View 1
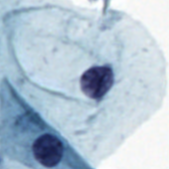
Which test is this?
Papanicolaou-stained cervical cytology.
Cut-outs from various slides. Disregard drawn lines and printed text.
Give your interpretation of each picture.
Interpretation: intermediate squamous cell(s).
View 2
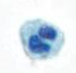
Interpretation: neutrophil(s).
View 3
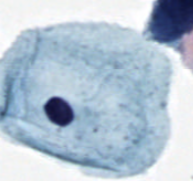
Seen here: intermediate squamous cell(s) (category: normal cellular component).
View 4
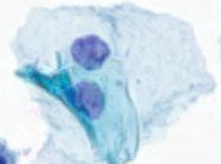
This shows intermediate squamous cell(s).
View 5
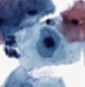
Intermediate squamous cell(s). Category: normal cellular component.
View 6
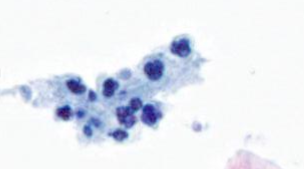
Neutrophil(s).